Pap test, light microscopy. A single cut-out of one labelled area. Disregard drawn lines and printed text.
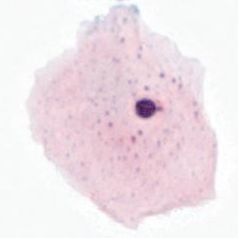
Finding: superficial squamous cell(s)
Category: normal cellular component